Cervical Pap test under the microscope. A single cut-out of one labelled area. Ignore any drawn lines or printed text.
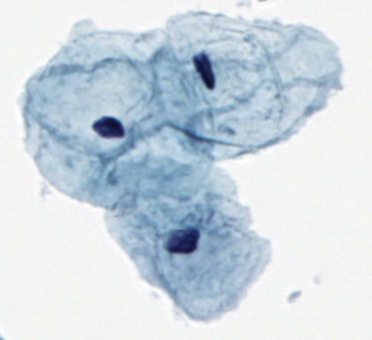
Seen here: intermediate squamous cell(s) (category: normal cellular component).